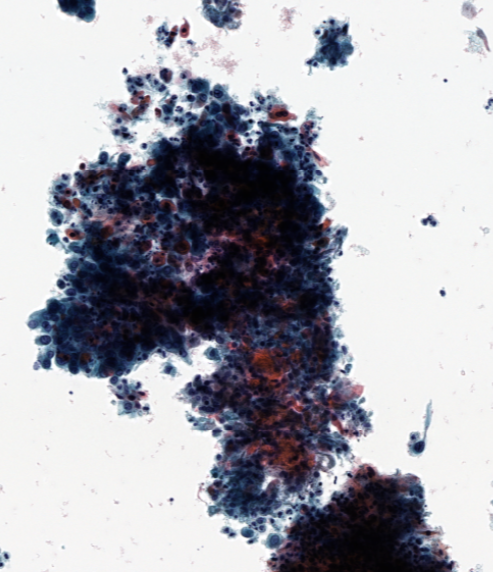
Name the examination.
Pap test, light microscopy.
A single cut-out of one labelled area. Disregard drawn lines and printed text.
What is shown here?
Squamous cell carcinoma (SCC). Category: epithelial cell abnormality, squamous.